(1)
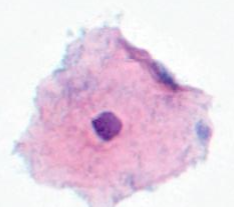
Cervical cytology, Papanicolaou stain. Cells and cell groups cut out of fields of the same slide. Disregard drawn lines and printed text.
The finding here is intermediate squamous cell(s).
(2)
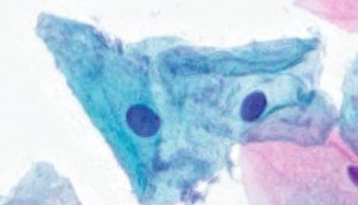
The finding here is intermediate squamous cell(s).
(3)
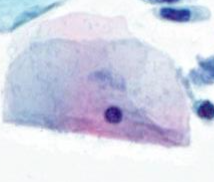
Superficial squamous cell(s).
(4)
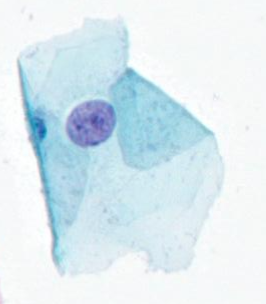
Intermediate squamous cell(s). Category: normal cellular component.